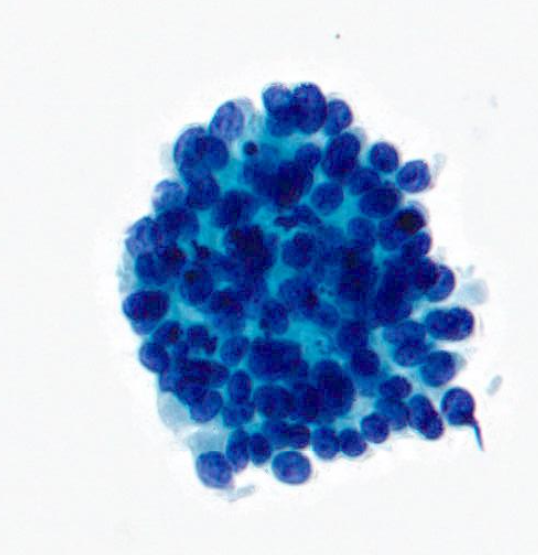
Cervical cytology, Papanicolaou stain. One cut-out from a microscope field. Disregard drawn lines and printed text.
Atypical endocervical cells, favor neoplastic.